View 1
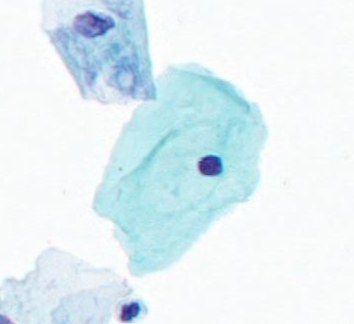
Pap test, light microscopy.
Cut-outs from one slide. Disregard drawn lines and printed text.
Interpretation: superficial squamous cell(s).
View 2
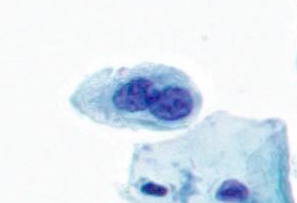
ASC-H.
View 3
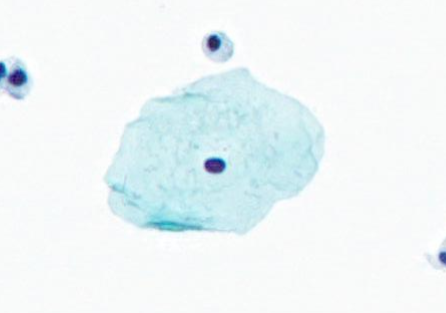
The finding here is superficial squamous cell(s).
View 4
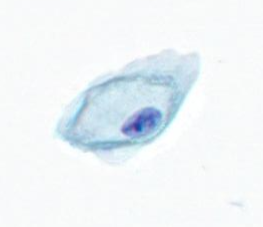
Interpretation: low-grade squamous intraepithelial lesion (LSIL).